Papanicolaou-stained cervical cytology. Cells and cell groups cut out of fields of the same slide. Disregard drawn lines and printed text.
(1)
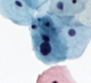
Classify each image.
Seen here: low-grade squamous intraepithelial lesion (LSIL) (category: epithelial cell abnormality, squamous).
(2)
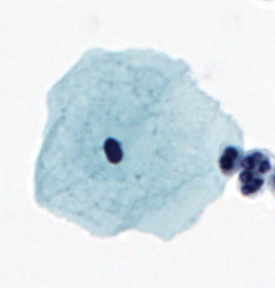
Interpretation: superficial squamous cell(s).
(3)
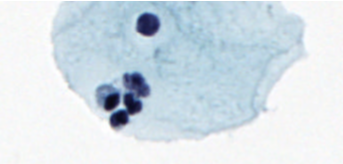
Superficial squamous cell(s).
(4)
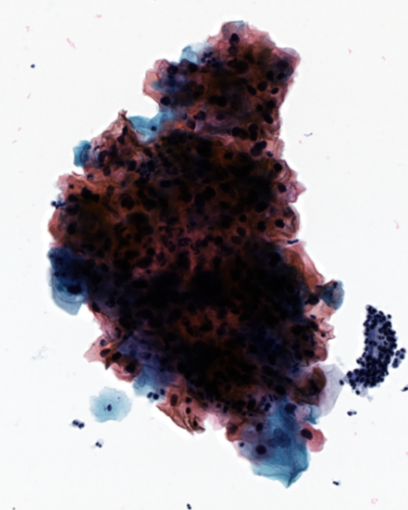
Read as low-grade squamous intraepithelial lesion (LSIL).